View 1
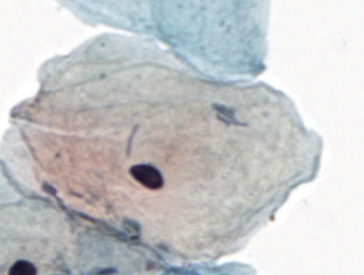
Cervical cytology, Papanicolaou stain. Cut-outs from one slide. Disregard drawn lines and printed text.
{"finding": "superficial squamous cell(s)", "category": "normal cellular component"}
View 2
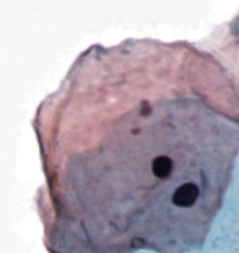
{"finding": "superficial squamous cell(s)", "category": "normal cellular component"}